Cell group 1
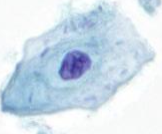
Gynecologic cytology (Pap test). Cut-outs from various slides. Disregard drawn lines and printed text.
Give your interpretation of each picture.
Intermediate squamous cell(s).
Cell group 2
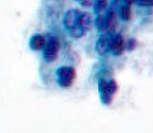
The finding here is neutrophil(s).
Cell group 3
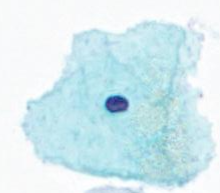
Seen here: superficial squamous cell(s) (category: normal cellular component).